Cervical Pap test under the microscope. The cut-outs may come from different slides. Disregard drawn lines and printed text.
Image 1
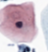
This shows superficial squamous cell(s).
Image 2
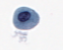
Read as parabasal cell(s).
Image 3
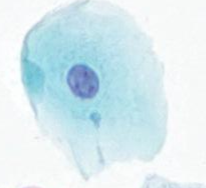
The finding here is intermediate squamous cell(s).